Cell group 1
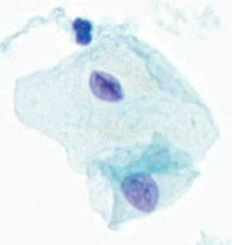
Cervical cytology, Papanicolaou stain.
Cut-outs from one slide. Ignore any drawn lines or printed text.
{"finding": "intermediate squamous cell(s)", "category": "normal cellular component"}
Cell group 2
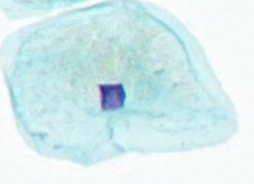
{"finding": "intermediate squamous cell(s)", "category": "normal cellular component"}
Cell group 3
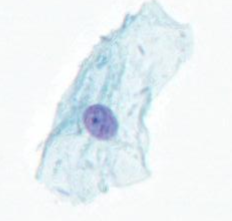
{"finding": "intermediate squamous cell(s)", "category": "normal cellular component"}
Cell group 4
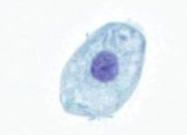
{"finding": "squamous metaplasia", "category": "non-neoplastic finding"}
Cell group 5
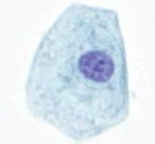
{"finding": "intermediate squamous cell(s)", "category": "normal cellular component"}